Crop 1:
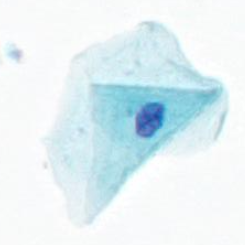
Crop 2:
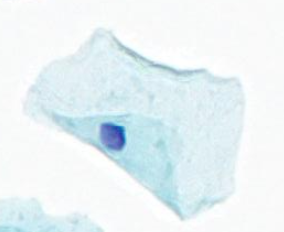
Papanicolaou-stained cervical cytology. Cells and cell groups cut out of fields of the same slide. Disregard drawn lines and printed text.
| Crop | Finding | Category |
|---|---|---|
| 1 | intermediate squamous cell(s) | normal cellular component |
| 2 | intermediate squamous cell(s) | normal cellular component |